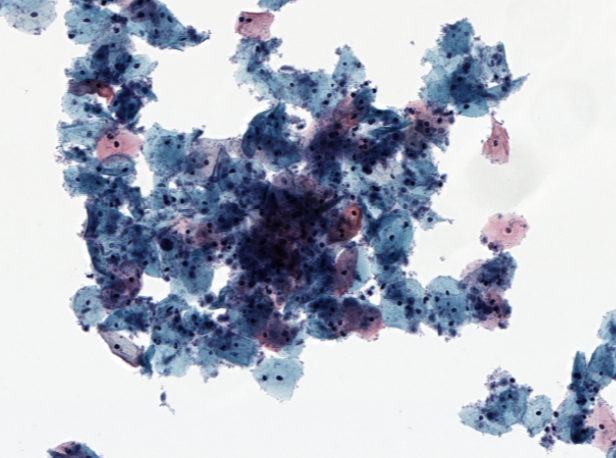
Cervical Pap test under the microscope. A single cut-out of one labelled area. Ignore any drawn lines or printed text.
The finding here is shift in flora suggestive of bacterial vaginosis.